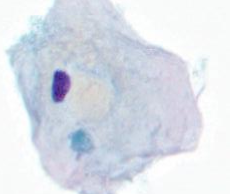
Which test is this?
Papanicolaou-stained cervical cytology.
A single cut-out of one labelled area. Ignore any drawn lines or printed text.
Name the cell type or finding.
This shows superficial squamous cell(s).